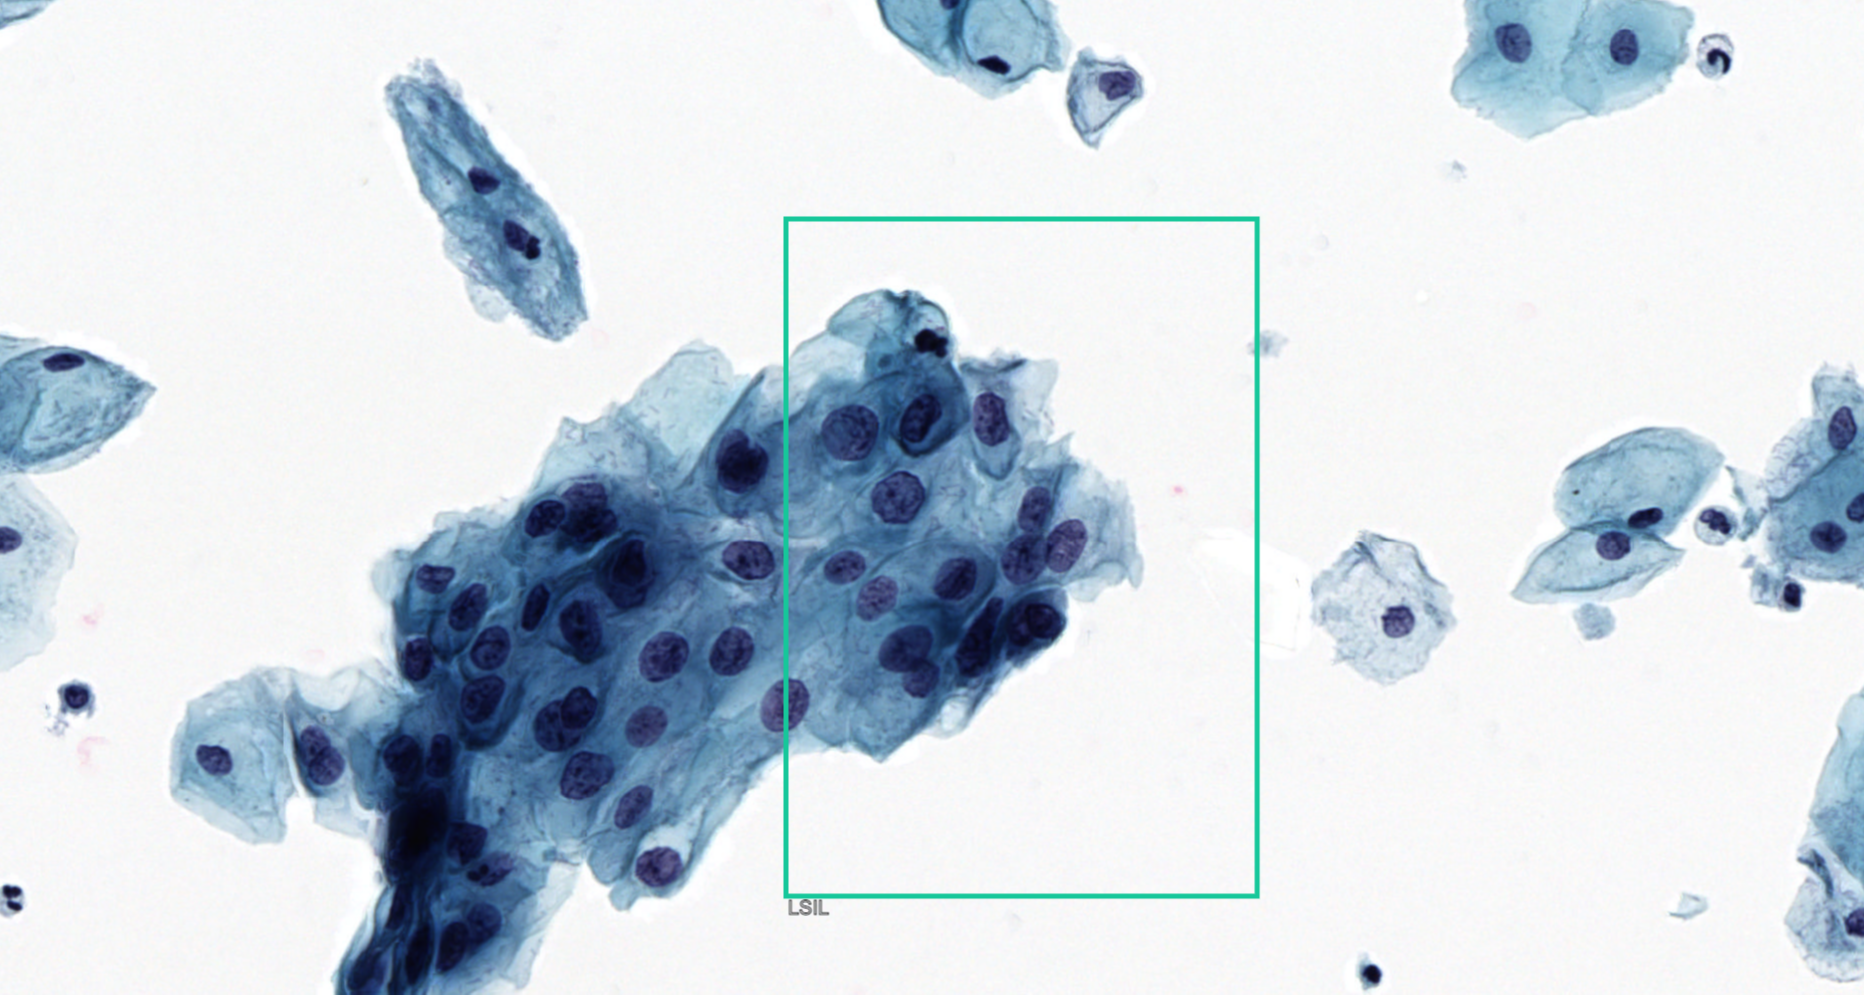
Papanicolaou-stained cervical cytology.
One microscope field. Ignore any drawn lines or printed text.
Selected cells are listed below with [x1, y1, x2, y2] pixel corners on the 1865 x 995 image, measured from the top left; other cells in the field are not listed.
1. Low-grade squamous intraepithelial lesion (LSIL): [786, 219, 1258, 897]
2. Intermediate squamous cell(s): [1270, 495, 1531, 731]
3. Intermediate squamous cell(s): [1455, 1, 1722, 198]
4. Intermediate squamous cell(s): [1523, 266, 1865, 621]